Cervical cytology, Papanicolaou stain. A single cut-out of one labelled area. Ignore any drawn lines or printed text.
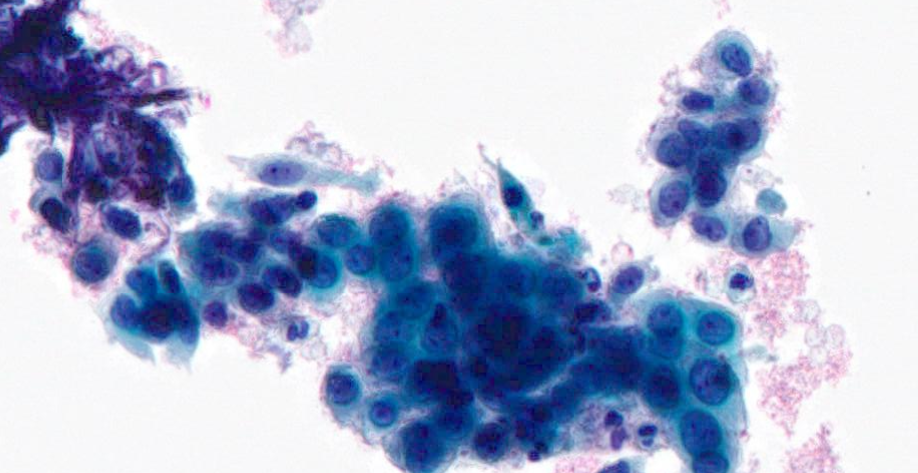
Seen here: HSIL (category: epithelial cell abnormality, squamous).